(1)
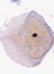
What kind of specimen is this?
Cervical Pap test under the microscope.
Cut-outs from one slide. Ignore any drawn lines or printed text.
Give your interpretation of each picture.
Superficial squamous cell(s).
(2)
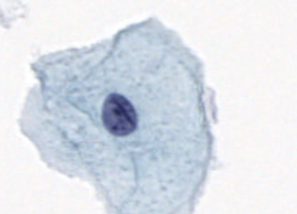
Intermediate squamous cell(s). Category: normal cellular component.
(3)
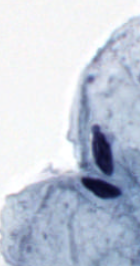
The finding here is superficial squamous cell(s).
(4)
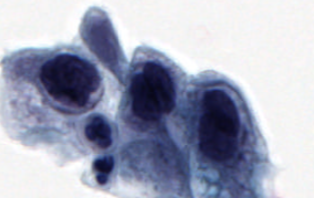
Interpretation: HSIL.